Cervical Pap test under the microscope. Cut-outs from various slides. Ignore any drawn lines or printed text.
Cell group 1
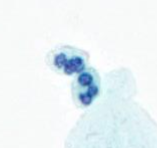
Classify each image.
The finding here is neutrophil(s).
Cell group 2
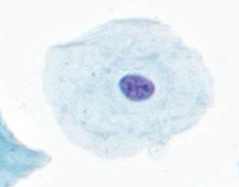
Read as intermediate squamous cell(s).
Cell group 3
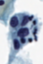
HSIL.
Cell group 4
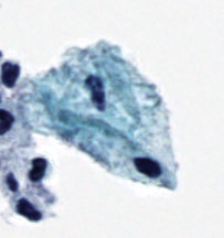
Shift in flora suggestive of bacterial vaginosis.